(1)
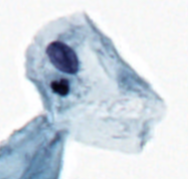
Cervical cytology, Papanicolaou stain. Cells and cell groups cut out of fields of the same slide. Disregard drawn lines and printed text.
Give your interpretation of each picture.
This shows intermediate squamous cell(s).
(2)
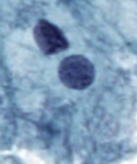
Seen here: intermediate squamous cell(s) (category: normal cellular component).
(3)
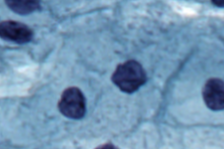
Read as intermediate squamous cell(s).
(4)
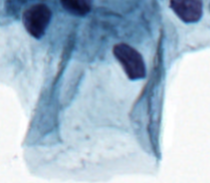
Interpretation: superficial squamous cell(s).
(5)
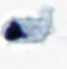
Neutrophil(s).
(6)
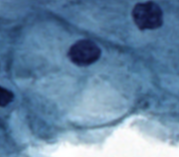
The finding here is intermediate squamous cell(s).
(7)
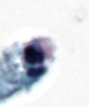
Interpretation: neutrophil(s).
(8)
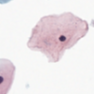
Interpretation: superficial squamous cell(s).